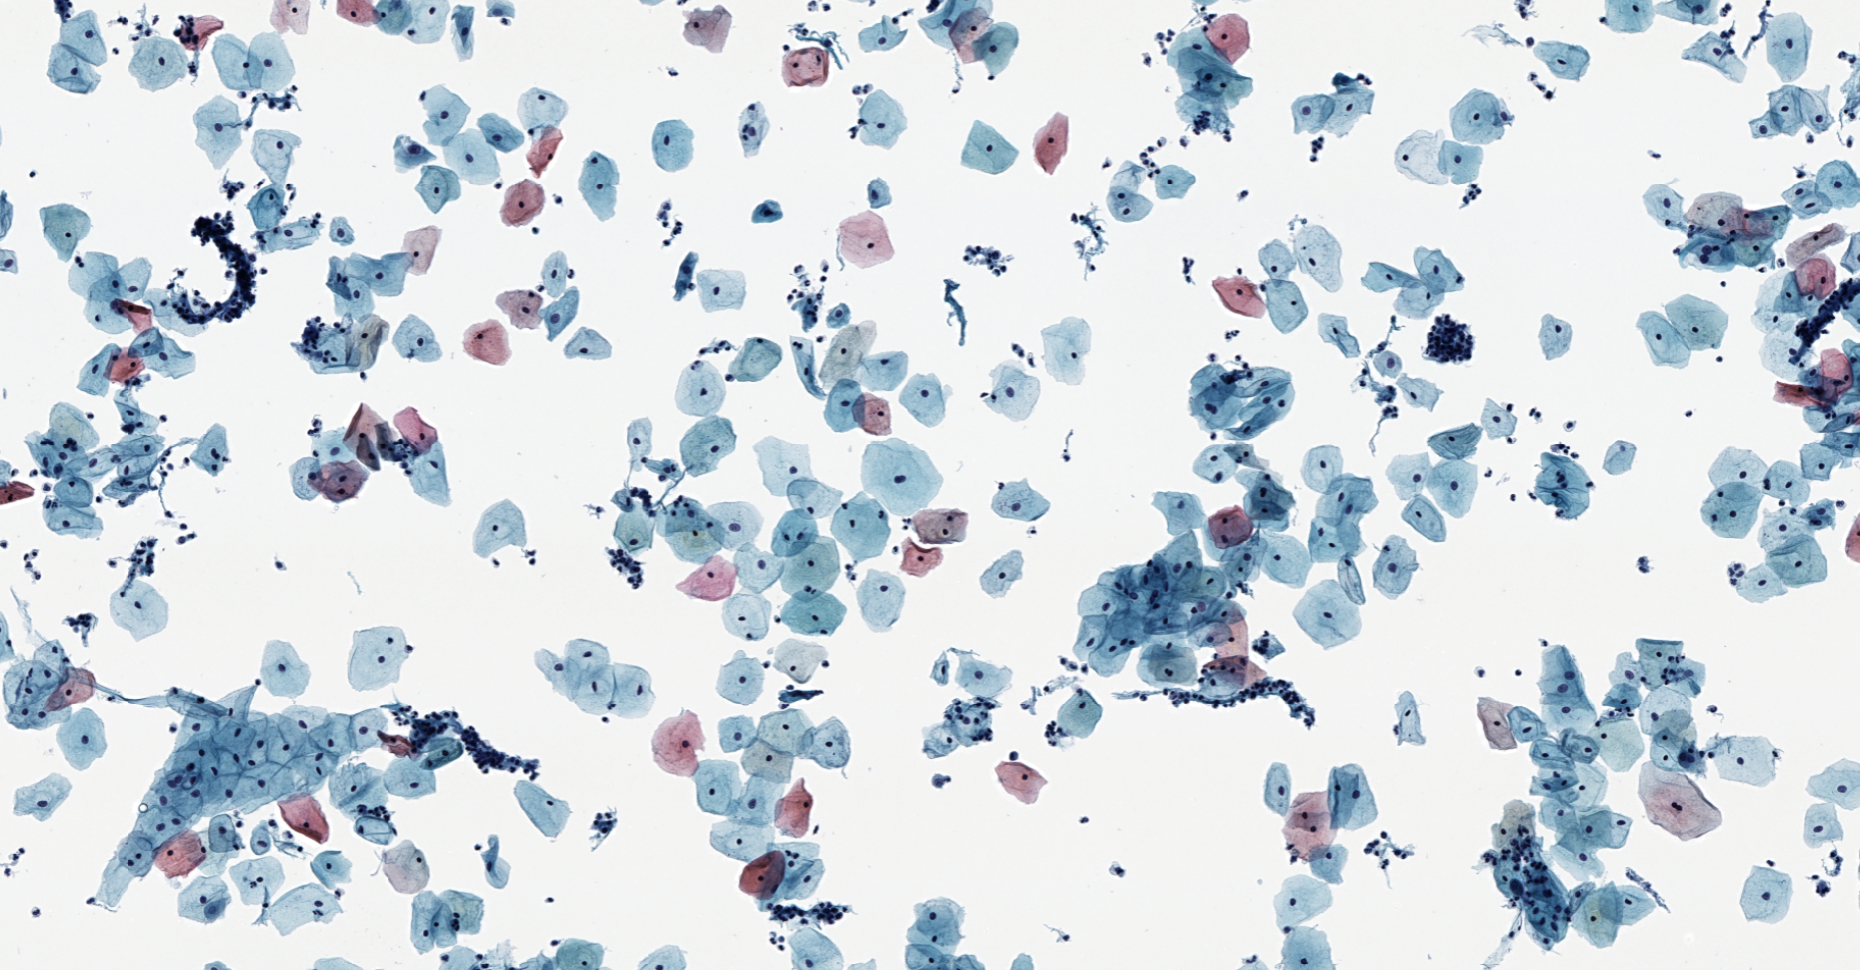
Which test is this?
Papanicolaou-stained cervical cytology.
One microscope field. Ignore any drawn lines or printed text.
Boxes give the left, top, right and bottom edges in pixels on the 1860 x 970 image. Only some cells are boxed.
- left=454, top=308, right=524, bottom=386: superficial squamous cell(s)
- left=485, top=171, right=578, bottom=227: superficial squamous cell(s)
- left=669, top=553, right=743, bottom=599: superficial squamous cell(s)
- left=710, top=696, right=860, bottom=781: intermediate squamous cell(s)
- left=736, top=298, right=939, bottom=430: intermediate squamous cell(s)
- left=759, top=429, right=893, bottom=638: intermediate squamous cell(s)
- left=825, top=202, right=912, bottom=289: superficial squamous cell(s)
- left=961, top=296, right=1146, bottom=478: intermediate squamous cell(s)
- left=997, top=751, right=1059, bottom=826: superficial squamous cell(s)
- left=1023, top=97, right=1091, bottom=179: superficial squamous cell(s)
- left=1072, top=537, right=1215, bottom=700: intermediate squamous cell(s)
- left=1216, top=264, right=1276, bottom=324: superficial squamous cell(s)
- left=1294, top=442, right=1460, bottom=664: intermediate squamous cell(s)